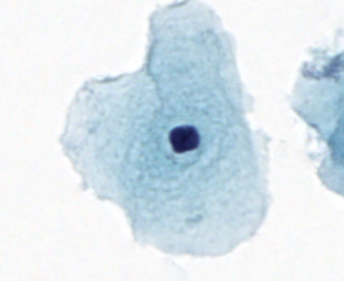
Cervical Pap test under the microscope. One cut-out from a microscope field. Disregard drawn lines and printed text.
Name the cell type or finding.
The finding here is intermediate squamous cell(s).